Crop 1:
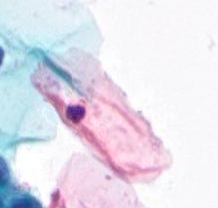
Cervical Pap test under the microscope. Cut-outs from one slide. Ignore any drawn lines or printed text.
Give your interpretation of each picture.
Interpretation: superficial squamous cell(s).
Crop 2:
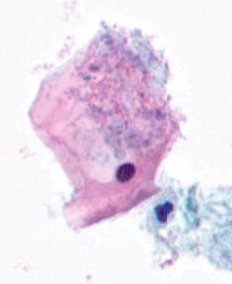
This shows superficial squamous cell(s).
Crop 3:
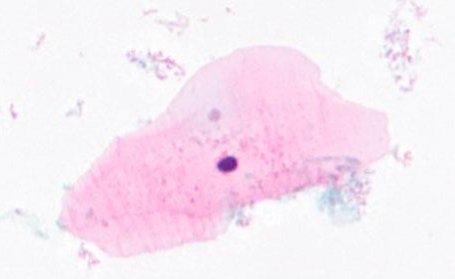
Superficial squamous cell(s).
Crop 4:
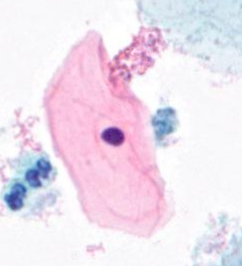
The finding here is superficial squamous cell(s).
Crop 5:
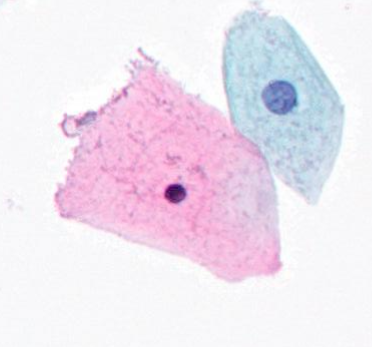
Seen here: superficial squamous cell(s) (category: normal cellular component).